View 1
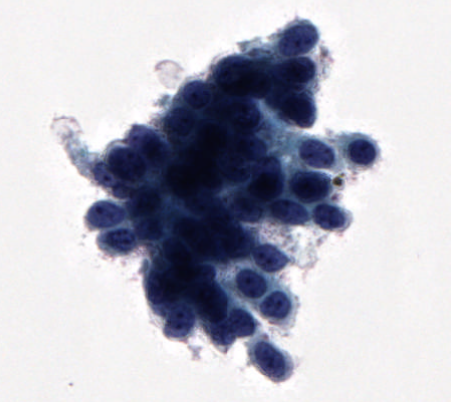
Gynecologic cytology (Pap test).
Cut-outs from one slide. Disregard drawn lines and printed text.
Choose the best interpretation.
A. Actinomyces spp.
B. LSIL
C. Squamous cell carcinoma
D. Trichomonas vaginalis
C. Squamous cell carcinoma
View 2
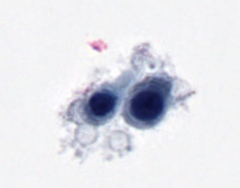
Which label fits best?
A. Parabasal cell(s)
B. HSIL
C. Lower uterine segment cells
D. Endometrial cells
A. Parabasal cell(s)
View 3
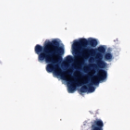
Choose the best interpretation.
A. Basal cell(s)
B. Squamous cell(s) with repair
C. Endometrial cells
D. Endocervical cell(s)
C. Endometrial cells